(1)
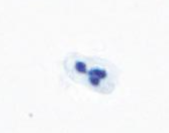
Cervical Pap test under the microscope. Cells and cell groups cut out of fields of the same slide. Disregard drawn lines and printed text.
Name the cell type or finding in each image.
Interpretation: neutrophil(s).
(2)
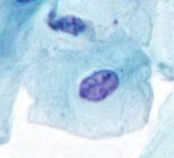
This shows intermediate squamous cell(s).
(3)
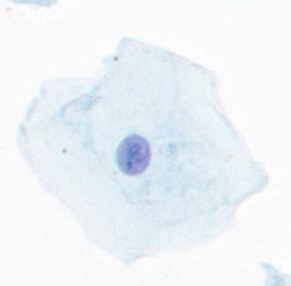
The finding here is intermediate squamous cell(s).
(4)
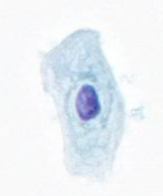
Interpretation: squamous cell(s) with a perinuclear halo.
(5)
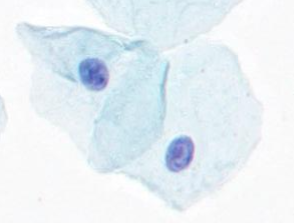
Seen here: intermediate squamous cell(s) (category: normal cellular component).
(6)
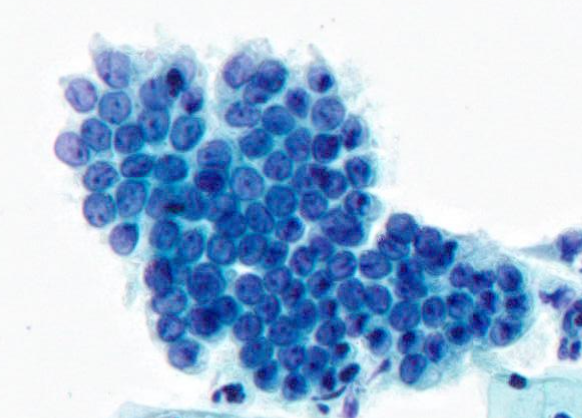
Interpretation: endocervical cell(s).
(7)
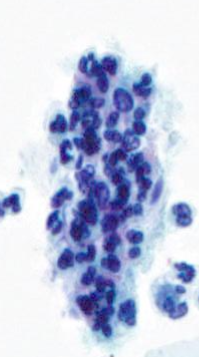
Interpretation: neutrophil(s).
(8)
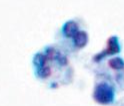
Neutrophil(s).